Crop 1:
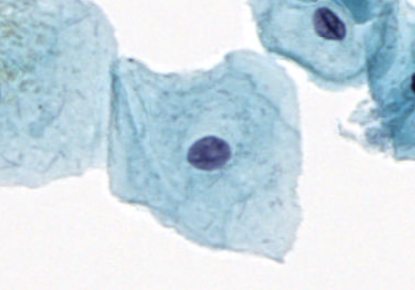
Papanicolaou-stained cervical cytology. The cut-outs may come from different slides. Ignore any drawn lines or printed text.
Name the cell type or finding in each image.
This shows intermediate squamous cell(s).
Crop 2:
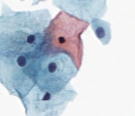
This shows intermediate squamous cell(s).
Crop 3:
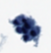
This shows endocervical glandular cell(s).